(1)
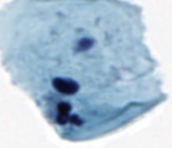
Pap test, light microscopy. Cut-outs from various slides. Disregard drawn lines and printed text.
Interpretation: superficial squamous cell(s).
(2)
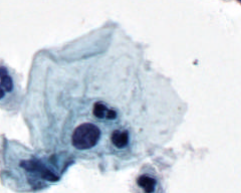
Interpretation: intermediate squamous cell(s).
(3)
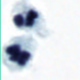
Read as polymorphonuclear neutrophil(s).
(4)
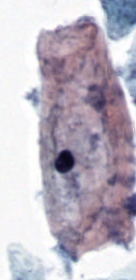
This shows shift in flora suggestive of bacterial vaginosis.
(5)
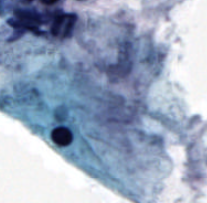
Superficial squamous cell(s).